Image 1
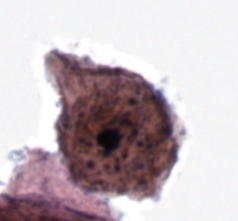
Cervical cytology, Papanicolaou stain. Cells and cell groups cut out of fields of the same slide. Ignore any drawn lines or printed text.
The finding here is superficial squamous cell(s).
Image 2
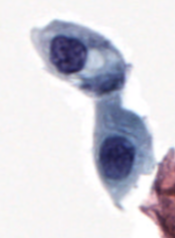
Seen here: squamous metaplasia (category: non-neoplastic finding).
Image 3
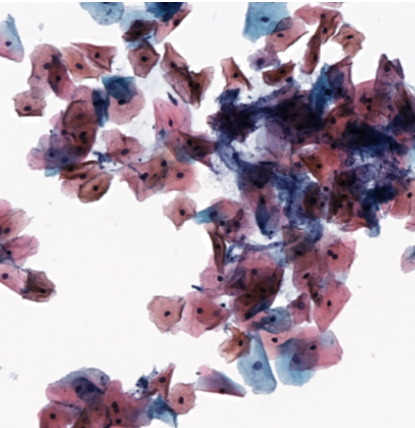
Seen here: fungal organisms morphologically consistent with Candida spp. (category: organism).
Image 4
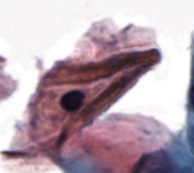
Interpretation: superficial squamous cell(s).
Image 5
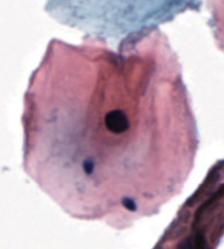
Superficial squamous cell(s). Category: normal cellular component.
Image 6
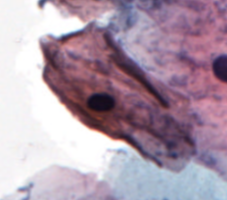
Interpretation: superficial squamous cell(s).
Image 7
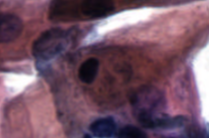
Read as superficial squamous cell(s).
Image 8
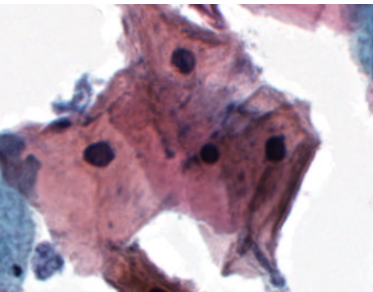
Superficial squamous cell(s). Category: normal cellular component.